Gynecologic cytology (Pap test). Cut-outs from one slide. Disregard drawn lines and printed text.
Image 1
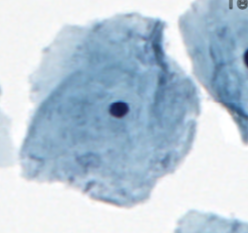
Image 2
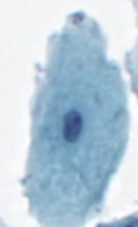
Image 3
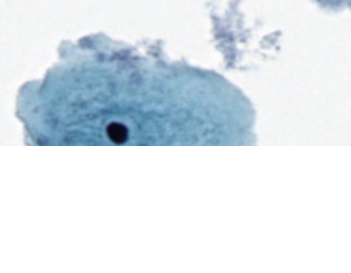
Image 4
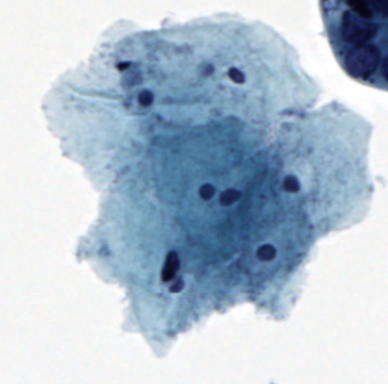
{"image_1": "superficial squamous cell(s)", "image_2": "intermediate squamous cell(s)", "image_3": "superficial squamous cell(s)", "image_4": "superficial squamous cell(s)"}